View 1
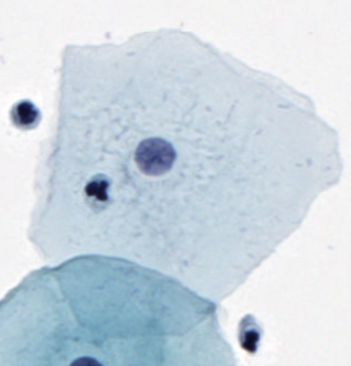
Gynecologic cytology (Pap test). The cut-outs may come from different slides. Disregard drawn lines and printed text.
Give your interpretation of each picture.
Intermediate squamous cell(s). Category: normal cellular component.
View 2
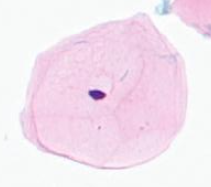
This shows superficial squamous cell(s).
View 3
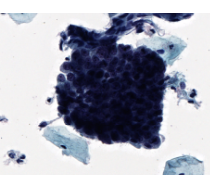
Read as atypical glandular cells, not otherwise specified (AGC-NOS).
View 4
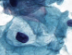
Read as low-grade squamous intraepithelial lesion (LSIL).
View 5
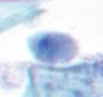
Trichomonas vaginalis. Category: organism.